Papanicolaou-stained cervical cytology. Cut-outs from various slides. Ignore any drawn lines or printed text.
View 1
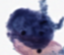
Gardnerella vaginalis. Category: organism.
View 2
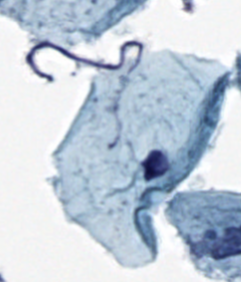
The finding here is superficial squamous cell(s).
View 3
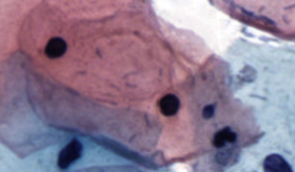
The finding here is superficial squamous cell(s).
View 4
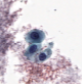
Seen here: squamous metaplasia (category: non-neoplastic finding).